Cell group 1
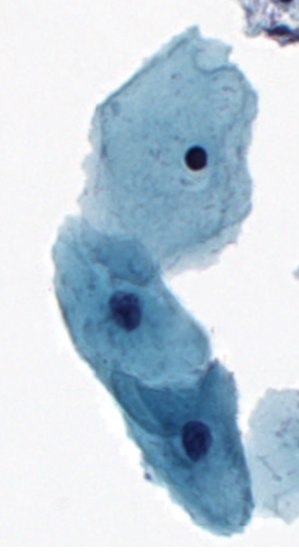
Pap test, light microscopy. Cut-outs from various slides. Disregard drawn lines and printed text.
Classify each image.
Intermediate squamous cell(s). Category: normal cellular component.
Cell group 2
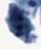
Shift in flora suggestive of bacterial vaginosis. Category: organism.
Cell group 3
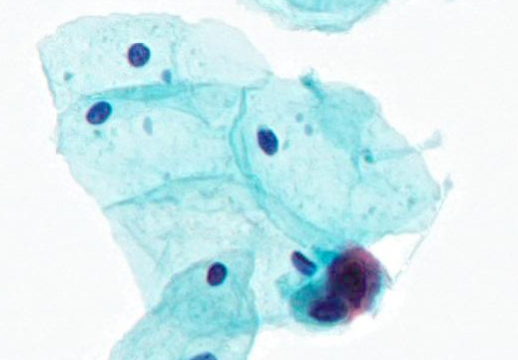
Atypical squamous cells of undetermined significance (ASC-US). Category: epithelial cell abnormality, squamous.
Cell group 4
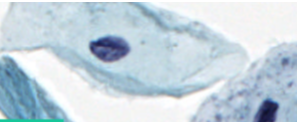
Seen here: intermediate squamous cell(s) (category: normal cellular component).